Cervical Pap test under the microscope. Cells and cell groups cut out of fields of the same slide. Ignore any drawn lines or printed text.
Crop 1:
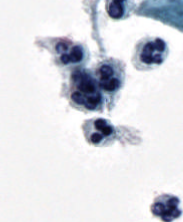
Read as polymorphonuclear neutrophil(s).
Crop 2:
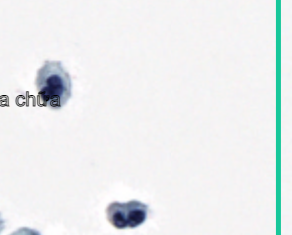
Polymorphonuclear neutrophil(s).
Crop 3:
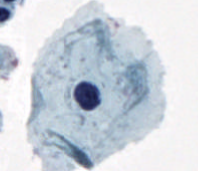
This shows intermediate squamous cell(s).
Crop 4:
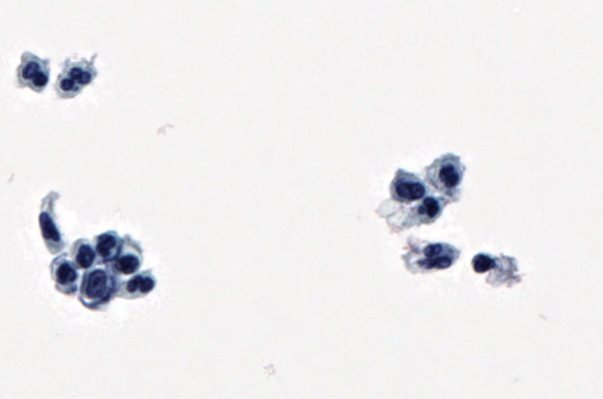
Interpretation: polymorphonuclear neutrophil(s).
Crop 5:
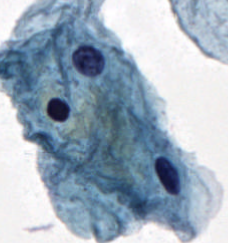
Read as intermediate squamous cell(s).
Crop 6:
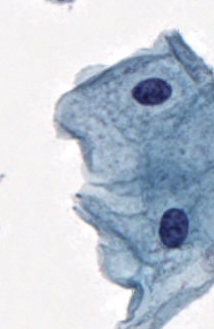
Intermediate squamous cell(s).
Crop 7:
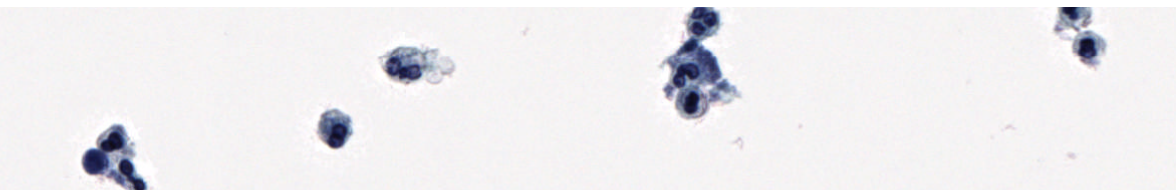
The finding here is polymorphonuclear neutrophil(s).
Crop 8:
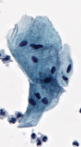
This shows intermediate squamous cell(s).